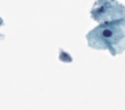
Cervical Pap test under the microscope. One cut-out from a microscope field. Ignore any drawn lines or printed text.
{"finding": "Trichomonas vaginalis", "category": "organism"}